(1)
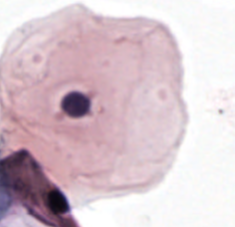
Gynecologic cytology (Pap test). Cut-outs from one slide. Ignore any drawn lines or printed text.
The finding here is superficial squamous cell(s).
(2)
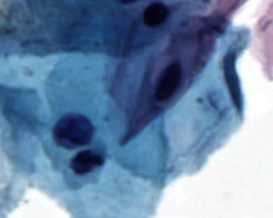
This shows intermediate squamous cell(s).
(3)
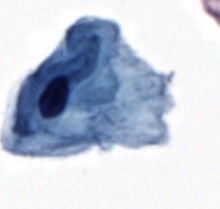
The finding here is intermediate squamous cell(s).
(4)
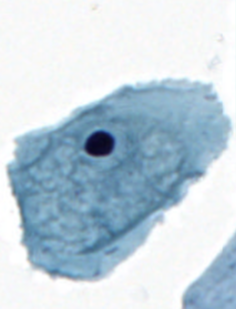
This shows superficial squamous cell(s).
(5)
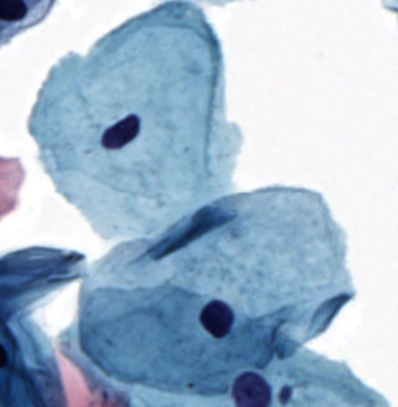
Read as superficial squamous cell(s).
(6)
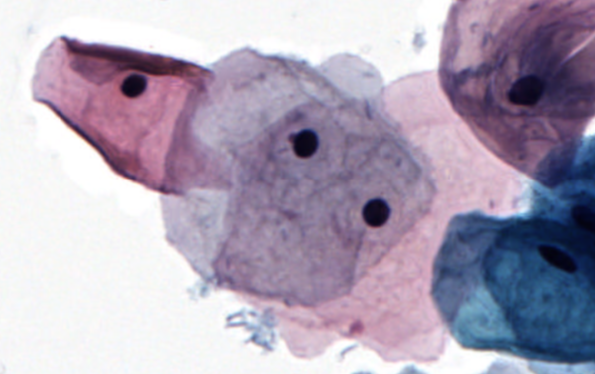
Read as superficial squamous cell(s).
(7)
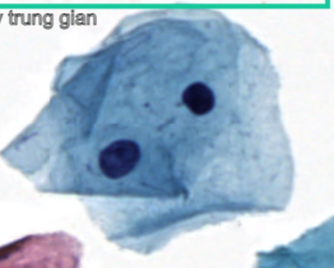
Interpretation: intermediate squamous cell(s).